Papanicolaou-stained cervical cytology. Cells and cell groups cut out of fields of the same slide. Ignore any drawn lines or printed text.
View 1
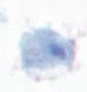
Interpretation: Trichomonas vaginalis.
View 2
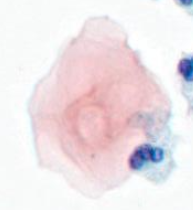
Read as superficial squamous cell(s).